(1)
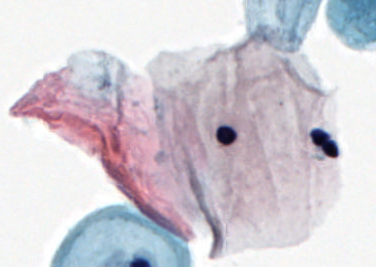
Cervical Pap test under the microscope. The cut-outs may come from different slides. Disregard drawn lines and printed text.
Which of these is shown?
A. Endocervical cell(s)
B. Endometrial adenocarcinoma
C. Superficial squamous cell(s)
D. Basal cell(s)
C. Superficial squamous cell(s)
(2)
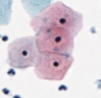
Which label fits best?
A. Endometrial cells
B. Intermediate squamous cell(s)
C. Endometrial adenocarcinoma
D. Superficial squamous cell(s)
D. Superficial squamous cell(s)
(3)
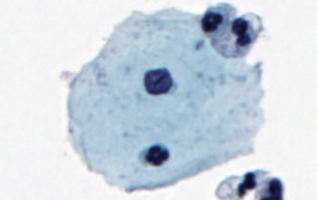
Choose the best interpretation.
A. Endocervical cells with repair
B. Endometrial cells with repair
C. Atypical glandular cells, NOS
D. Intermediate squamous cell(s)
D. Intermediate squamous cell(s)